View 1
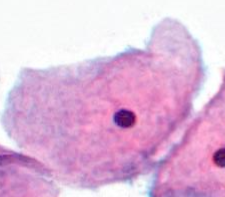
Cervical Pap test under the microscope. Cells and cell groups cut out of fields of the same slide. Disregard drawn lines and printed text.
Interpretation: superficial squamous cell(s).
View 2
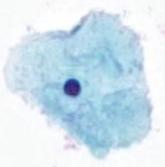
Superficial squamous cell(s).
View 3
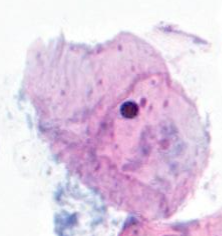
Interpretation: Gardnerella vaginalis (shift in flora suggestive of bacterial vaginosis).